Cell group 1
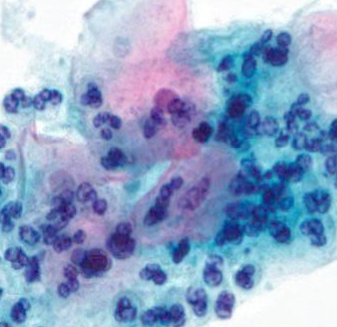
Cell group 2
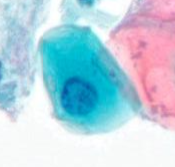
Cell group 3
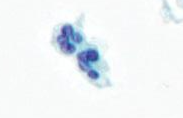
Gynecologic cytology (Pap test).
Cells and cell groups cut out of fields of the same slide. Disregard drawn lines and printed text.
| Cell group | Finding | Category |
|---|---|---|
| 1 | polymorphonuclear neutrophil(s) | - |
| 2 | squamous metaplasia | non-neoplastic finding |
| 3 | polymorphonuclear neutrophil(s) | - |